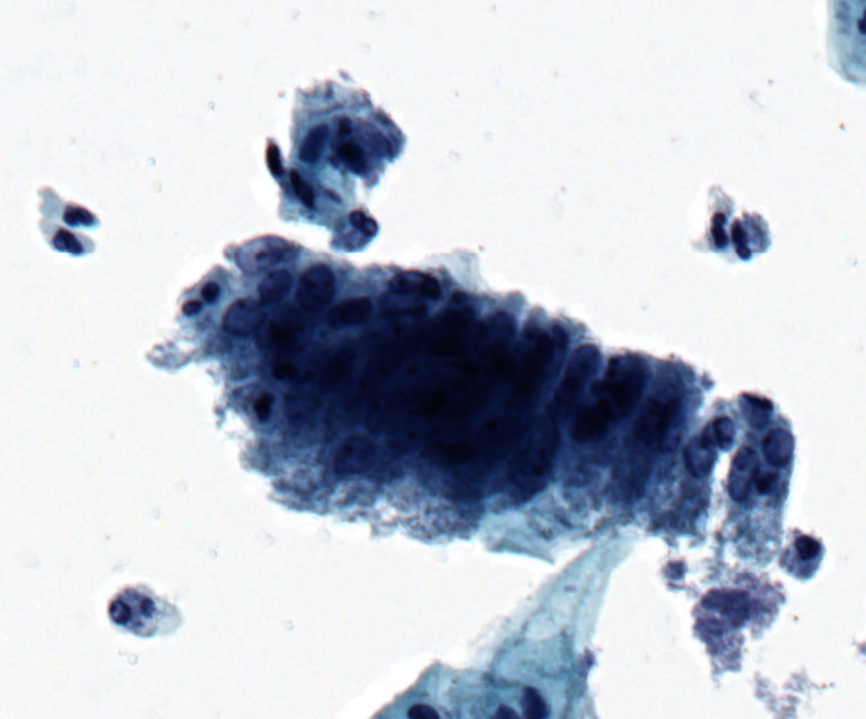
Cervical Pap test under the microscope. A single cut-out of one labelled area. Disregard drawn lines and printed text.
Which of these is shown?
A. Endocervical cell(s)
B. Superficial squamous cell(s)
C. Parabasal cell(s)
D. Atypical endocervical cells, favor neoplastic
A. Endocervical cell(s)